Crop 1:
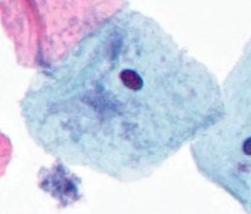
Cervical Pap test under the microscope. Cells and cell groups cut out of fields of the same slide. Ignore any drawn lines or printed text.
Superficial squamous cell(s). Category: normal cellular component.
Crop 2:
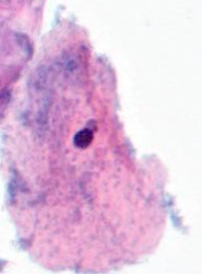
Seen here: Gardnerella vaginalis (category: organism).
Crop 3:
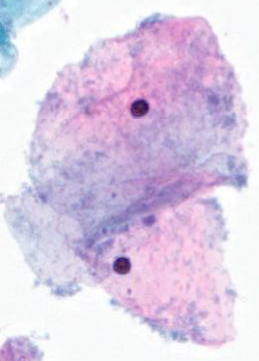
Seen here: Gardnerella vaginalis (category: organism).
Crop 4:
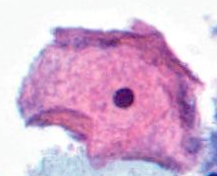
Superficial squamous cell(s). Category: normal cellular component.
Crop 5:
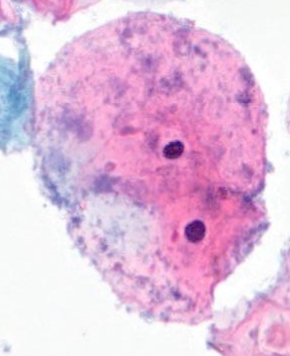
Interpretation: Gardnerella vaginalis.
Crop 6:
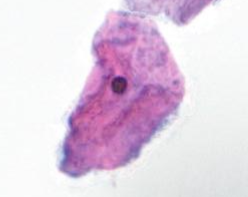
Gardnerella vaginalis. Category: organism.
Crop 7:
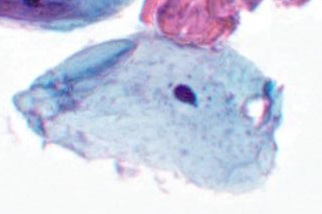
Superficial squamous cell(s).
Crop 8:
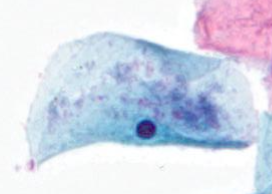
The finding here is superficial squamous cell(s).